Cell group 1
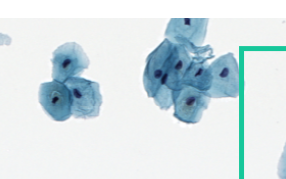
Papanicolaou-stained cervical cytology.
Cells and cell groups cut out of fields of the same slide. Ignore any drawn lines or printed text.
Read as intermediate squamous cell(s).
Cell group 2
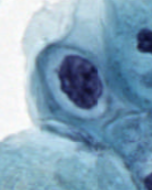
The finding here is LSIL.
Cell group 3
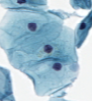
Intermediate squamous cell(s).
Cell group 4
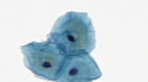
Interpretation: intermediate squamous cell(s).
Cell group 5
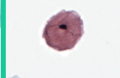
Superficial squamous cell(s). Category: normal cellular component.